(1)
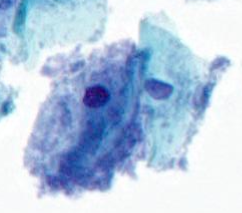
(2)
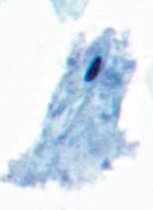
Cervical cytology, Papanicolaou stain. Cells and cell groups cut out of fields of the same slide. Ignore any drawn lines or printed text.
Image 1: shift in flora suggestive of bacterial vaginosis
Image 2: shift in flora suggestive of bacterial vaginosis